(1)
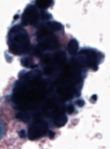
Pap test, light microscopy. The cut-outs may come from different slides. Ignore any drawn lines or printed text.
This shows HSV-infected cell(s).
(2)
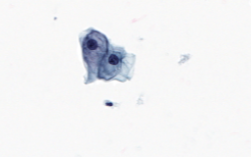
Read as low-grade squamous intraepithelial lesion (LSIL).
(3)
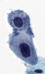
Interpretation: HSIL.